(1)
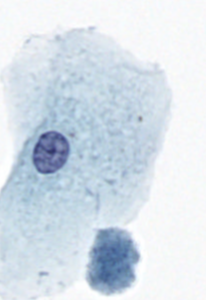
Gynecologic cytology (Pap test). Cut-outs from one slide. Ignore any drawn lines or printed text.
Finding: intermediate squamous cell(s)
Category: normal cellular component
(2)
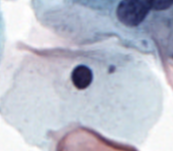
Finding: superficial squamous cell(s)
Category: normal cellular component
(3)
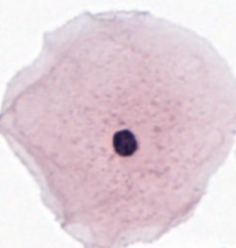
Finding: superficial squamous cell(s)
Category: normal cellular component
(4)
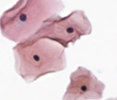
Finding: superficial squamous cell(s)
Category: normal cellular component